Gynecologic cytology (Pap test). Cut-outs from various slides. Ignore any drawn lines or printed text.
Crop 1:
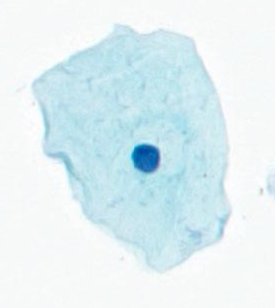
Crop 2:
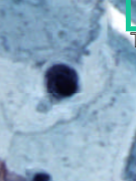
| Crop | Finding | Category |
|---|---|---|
| 1 | superficial squamous cell(s) | normal cellular component |
| 2 | intermediate squamous cell(s) | normal cellular component |